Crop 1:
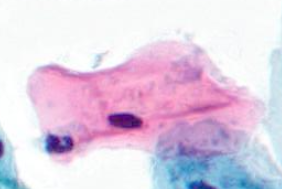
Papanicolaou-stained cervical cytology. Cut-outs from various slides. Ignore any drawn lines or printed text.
{"finding": "superficial squamous cell(s)", "category": "normal cellular component"}
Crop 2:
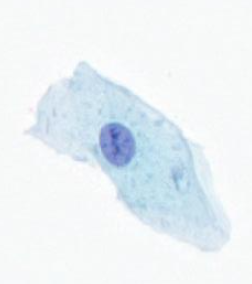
{"finding": "intermediate squamous cell(s)", "category": "normal cellular component"}
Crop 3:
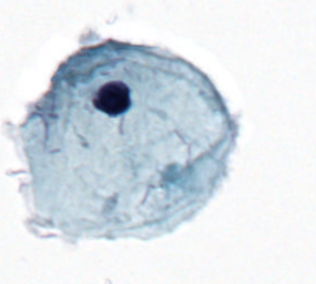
{"finding": "intermediate squamous cell(s)", "category": "normal cellular component"}
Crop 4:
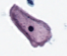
{"finding": "superficial squamous cell(s)", "category": "normal cellular component"}
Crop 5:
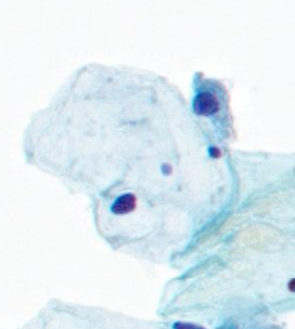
{"finding": "superficial squamous cell(s)", "category": "normal cellular component"}
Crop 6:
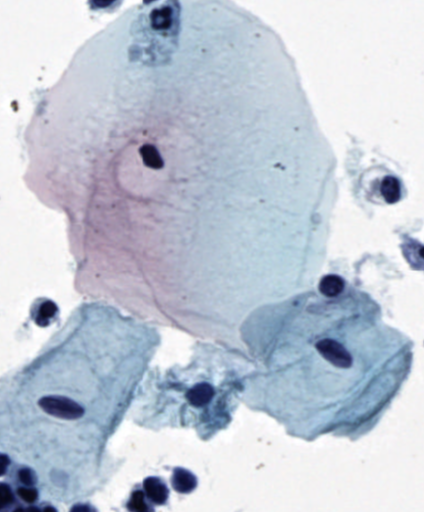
{"finding": "superficial squamous cell(s)", "category": "normal cellular component"}